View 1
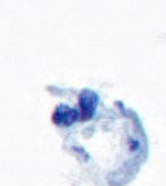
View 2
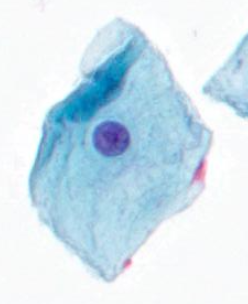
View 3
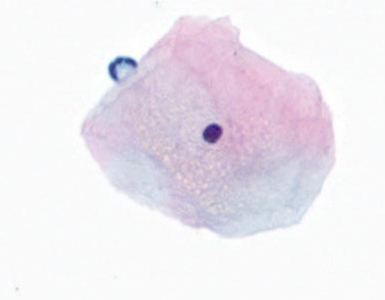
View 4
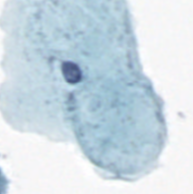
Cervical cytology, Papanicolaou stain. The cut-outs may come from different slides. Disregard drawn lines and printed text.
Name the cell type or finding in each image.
View 1: neutrophil(s)
View 2: intermediate squamous cell(s)
View 3: superficial squamous cell(s)
View 4: superficial squamous cell(s)